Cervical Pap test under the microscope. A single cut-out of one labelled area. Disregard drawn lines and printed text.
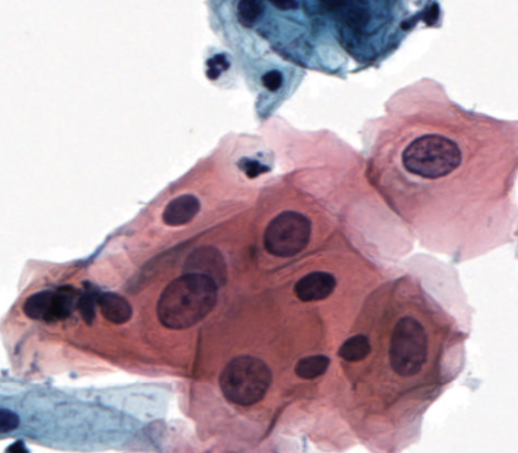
Seen here: low-grade squamous intraepithelial lesion (LSIL) (category: epithelial cell abnormality, squamous).